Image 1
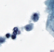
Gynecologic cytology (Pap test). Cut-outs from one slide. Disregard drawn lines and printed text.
{"finding": "Trichomonas vaginalis", "category": "organism"}
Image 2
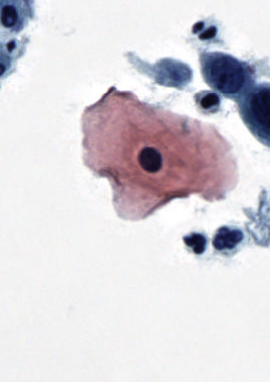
{"finding": "superficial squamous cell(s)", "category": "normal cellular component"}
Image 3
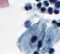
{"finding": "Trichomonas vaginalis", "category": "organism"}